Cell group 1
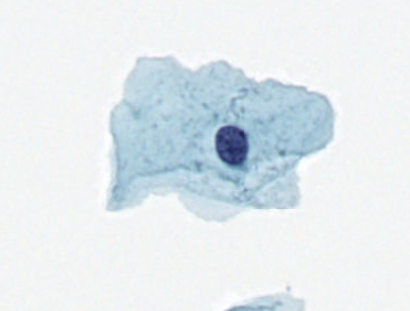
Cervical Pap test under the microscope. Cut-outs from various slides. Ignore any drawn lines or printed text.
The finding here is intermediate squamous cell(s).
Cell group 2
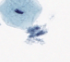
This shows Trichomonas vaginalis.
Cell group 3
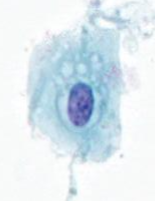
Intermediate squamous cell(s). Category: normal cellular component.
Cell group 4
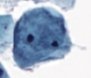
Read as Gardnerella vaginalis (shift in flora suggestive of bacterial vaginosis).
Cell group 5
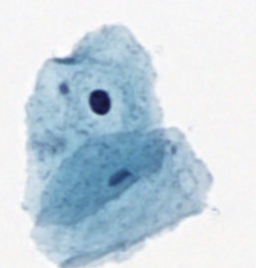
Seen here: intermediate squamous cell(s) (category: normal cellular component).